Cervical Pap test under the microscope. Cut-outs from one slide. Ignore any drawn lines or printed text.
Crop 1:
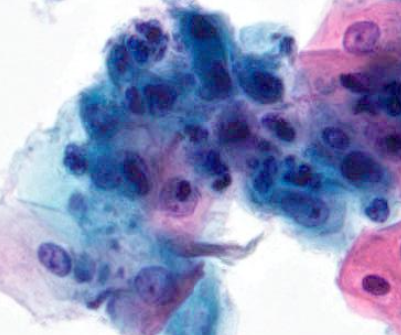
Finding: low-grade squamous intraepithelial lesion (LSIL)
Category: epithelial cell abnormality, squamous
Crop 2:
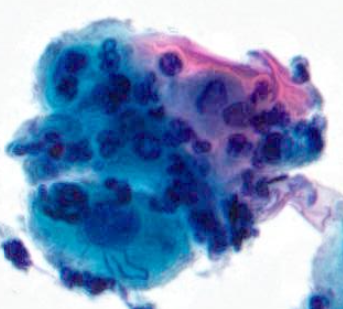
Finding: squamous cell(s) with repair
Category: non-neoplastic finding
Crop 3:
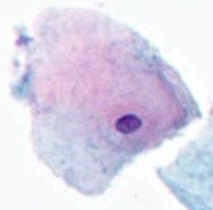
Finding: superficial squamous cell(s)
Category: normal cellular component
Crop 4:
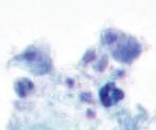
Finding: Trichomonas vaginalis
Category: organism
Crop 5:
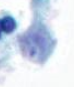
Finding: Trichomonas vaginalis
Category: organism